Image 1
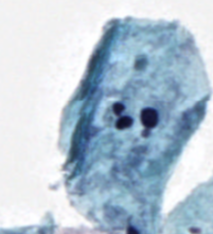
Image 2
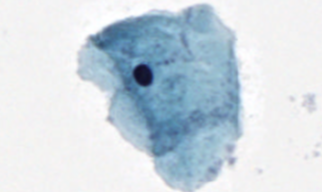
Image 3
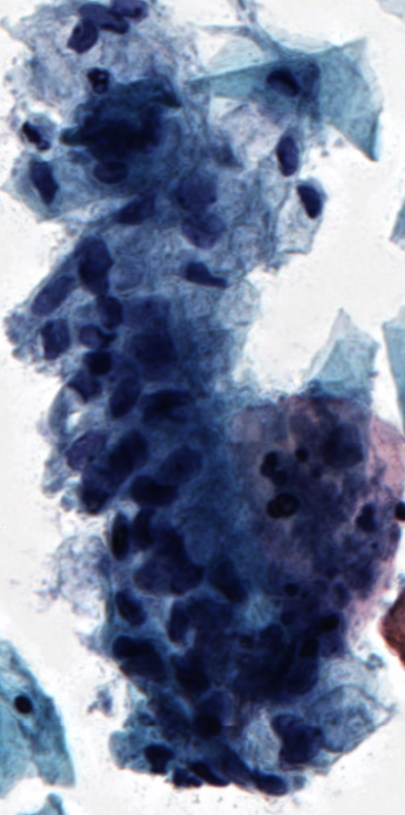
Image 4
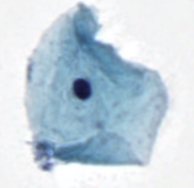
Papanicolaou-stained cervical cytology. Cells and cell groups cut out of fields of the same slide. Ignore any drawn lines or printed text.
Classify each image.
Image 1: superficial squamous cell(s)
Image 2: superficial squamous cell(s)
Image 3: endocervical cell(s)
Image 4: superficial squamous cell(s)